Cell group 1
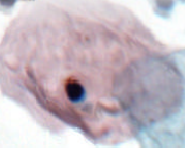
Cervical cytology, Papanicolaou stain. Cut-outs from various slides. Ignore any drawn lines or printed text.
Read as superficial squamous cell(s).
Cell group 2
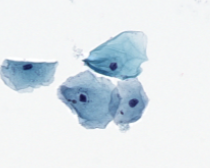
Intermediate squamous cell(s).
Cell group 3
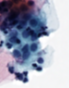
Read as squamous metaplasia.
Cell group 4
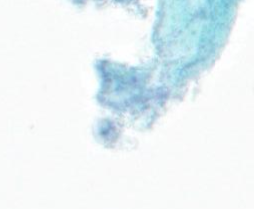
Interpretation: Trichomonas vaginalis.
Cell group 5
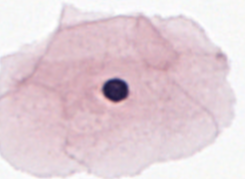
Interpretation: superficial squamous cell(s).
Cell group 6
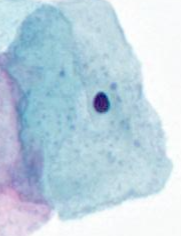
The finding here is superficial squamous cell(s).